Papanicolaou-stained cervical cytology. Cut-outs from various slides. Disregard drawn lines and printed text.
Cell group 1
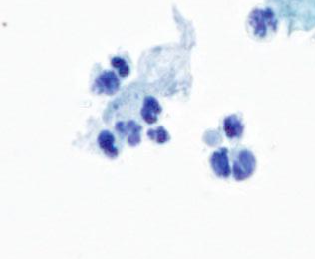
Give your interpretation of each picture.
Interpretation: neutrophil(s).
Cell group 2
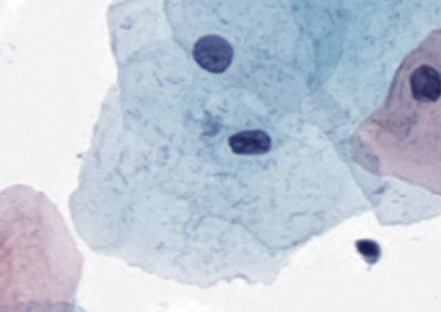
This shows intermediate squamous cell(s).
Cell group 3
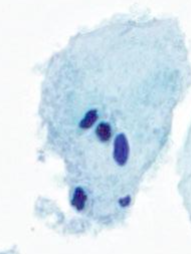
Read as superficial squamous cell(s).
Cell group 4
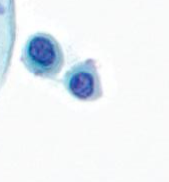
This shows HSIL.
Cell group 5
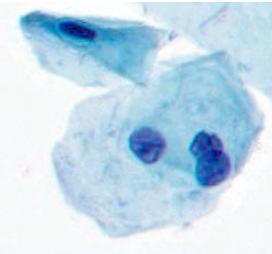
Intermediate squamous cell(s). Category: normal cellular component.